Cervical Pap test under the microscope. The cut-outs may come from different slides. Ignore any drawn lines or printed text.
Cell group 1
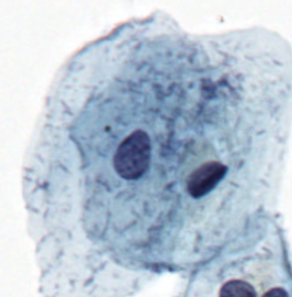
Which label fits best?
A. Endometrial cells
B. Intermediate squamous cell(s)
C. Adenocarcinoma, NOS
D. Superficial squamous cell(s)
B. Intermediate squamous cell(s)
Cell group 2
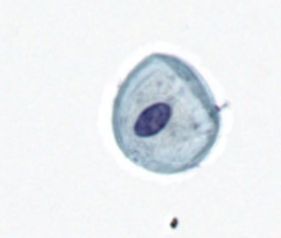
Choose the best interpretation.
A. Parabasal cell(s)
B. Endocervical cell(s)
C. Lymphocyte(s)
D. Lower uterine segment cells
A. Parabasal cell(s)
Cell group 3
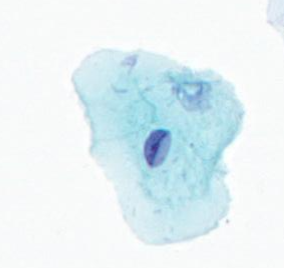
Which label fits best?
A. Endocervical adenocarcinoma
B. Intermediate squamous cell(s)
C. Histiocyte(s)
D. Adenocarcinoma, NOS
B. Intermediate squamous cell(s)